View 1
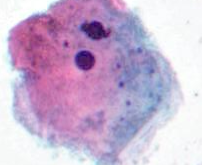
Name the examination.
Papanicolaou-stained cervical cytology.
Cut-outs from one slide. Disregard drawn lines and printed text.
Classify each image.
Read as superficial squamous cell(s).
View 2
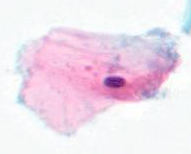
Superficial squamous cell(s). Category: normal cellular component.
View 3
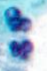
Interpretation: polymorphonuclear neutrophil(s).
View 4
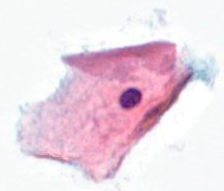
Superficial squamous cell(s). Category: normal cellular component.